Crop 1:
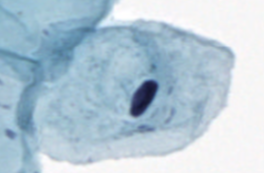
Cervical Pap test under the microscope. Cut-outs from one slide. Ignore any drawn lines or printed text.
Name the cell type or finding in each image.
Superficial squamous cell(s).
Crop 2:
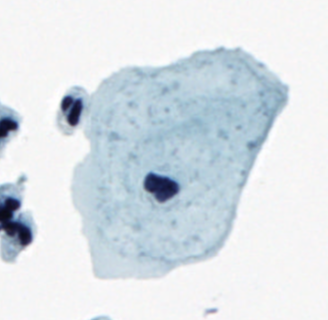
Interpretation: superficial squamous cell(s).
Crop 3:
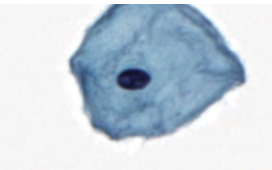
Intermediate squamous cell(s).
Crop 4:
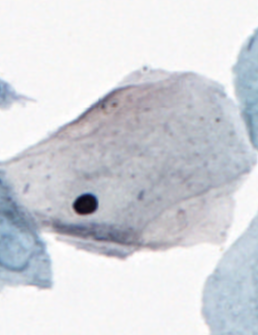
Superficial squamous cell(s). Category: normal cellular component.
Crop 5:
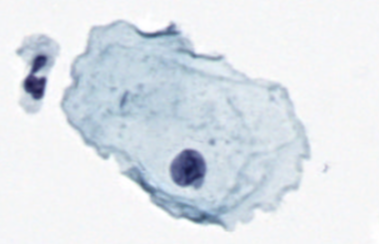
Intermediate squamous cell(s). Category: normal cellular component.